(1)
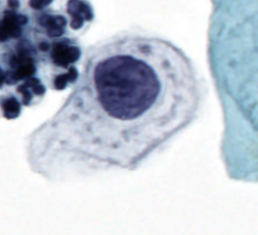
Cervical cytology, Papanicolaou stain.
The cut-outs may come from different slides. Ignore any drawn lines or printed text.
Finding: ASC-H
Category: epithelial cell abnormality, squamous
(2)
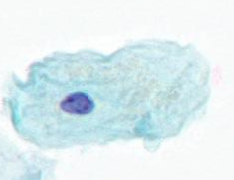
Finding: intermediate squamous cell(s)
Category: normal cellular component
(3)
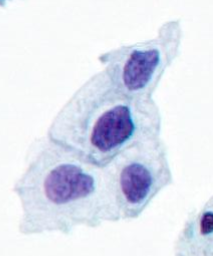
Finding: low-grade squamous intraepithelial lesion (LSIL)
Category: epithelial cell abnormality, squamous
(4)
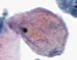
Finding: Gardnerella vaginalis
Category: organism
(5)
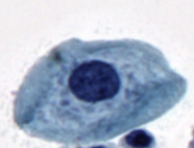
Finding: squamous metaplasia
Category: non-neoplastic finding